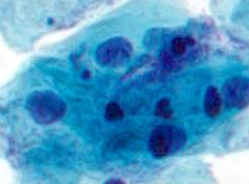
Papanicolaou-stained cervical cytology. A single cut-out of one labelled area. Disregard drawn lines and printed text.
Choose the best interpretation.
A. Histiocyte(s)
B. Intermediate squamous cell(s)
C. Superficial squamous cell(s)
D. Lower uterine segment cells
B. Intermediate squamous cell(s)